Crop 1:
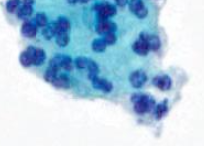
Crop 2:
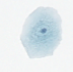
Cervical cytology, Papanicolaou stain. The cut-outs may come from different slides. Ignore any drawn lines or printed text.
Crop 1: neutrophil(s)
Crop 2: superficial squamous cell(s)